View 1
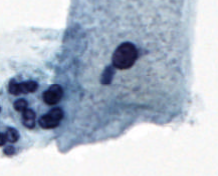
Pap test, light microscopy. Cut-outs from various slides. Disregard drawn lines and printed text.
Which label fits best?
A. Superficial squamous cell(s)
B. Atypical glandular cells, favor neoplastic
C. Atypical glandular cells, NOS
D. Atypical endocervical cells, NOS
A. Superficial squamous cell(s)
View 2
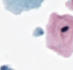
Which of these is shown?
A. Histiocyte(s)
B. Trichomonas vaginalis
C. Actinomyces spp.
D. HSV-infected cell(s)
B. Trichomonas vaginalis
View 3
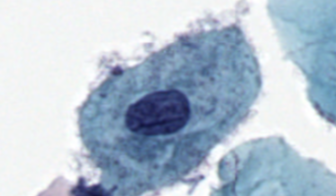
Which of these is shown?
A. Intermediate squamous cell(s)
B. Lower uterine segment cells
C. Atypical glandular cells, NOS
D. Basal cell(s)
A. Intermediate squamous cell(s)